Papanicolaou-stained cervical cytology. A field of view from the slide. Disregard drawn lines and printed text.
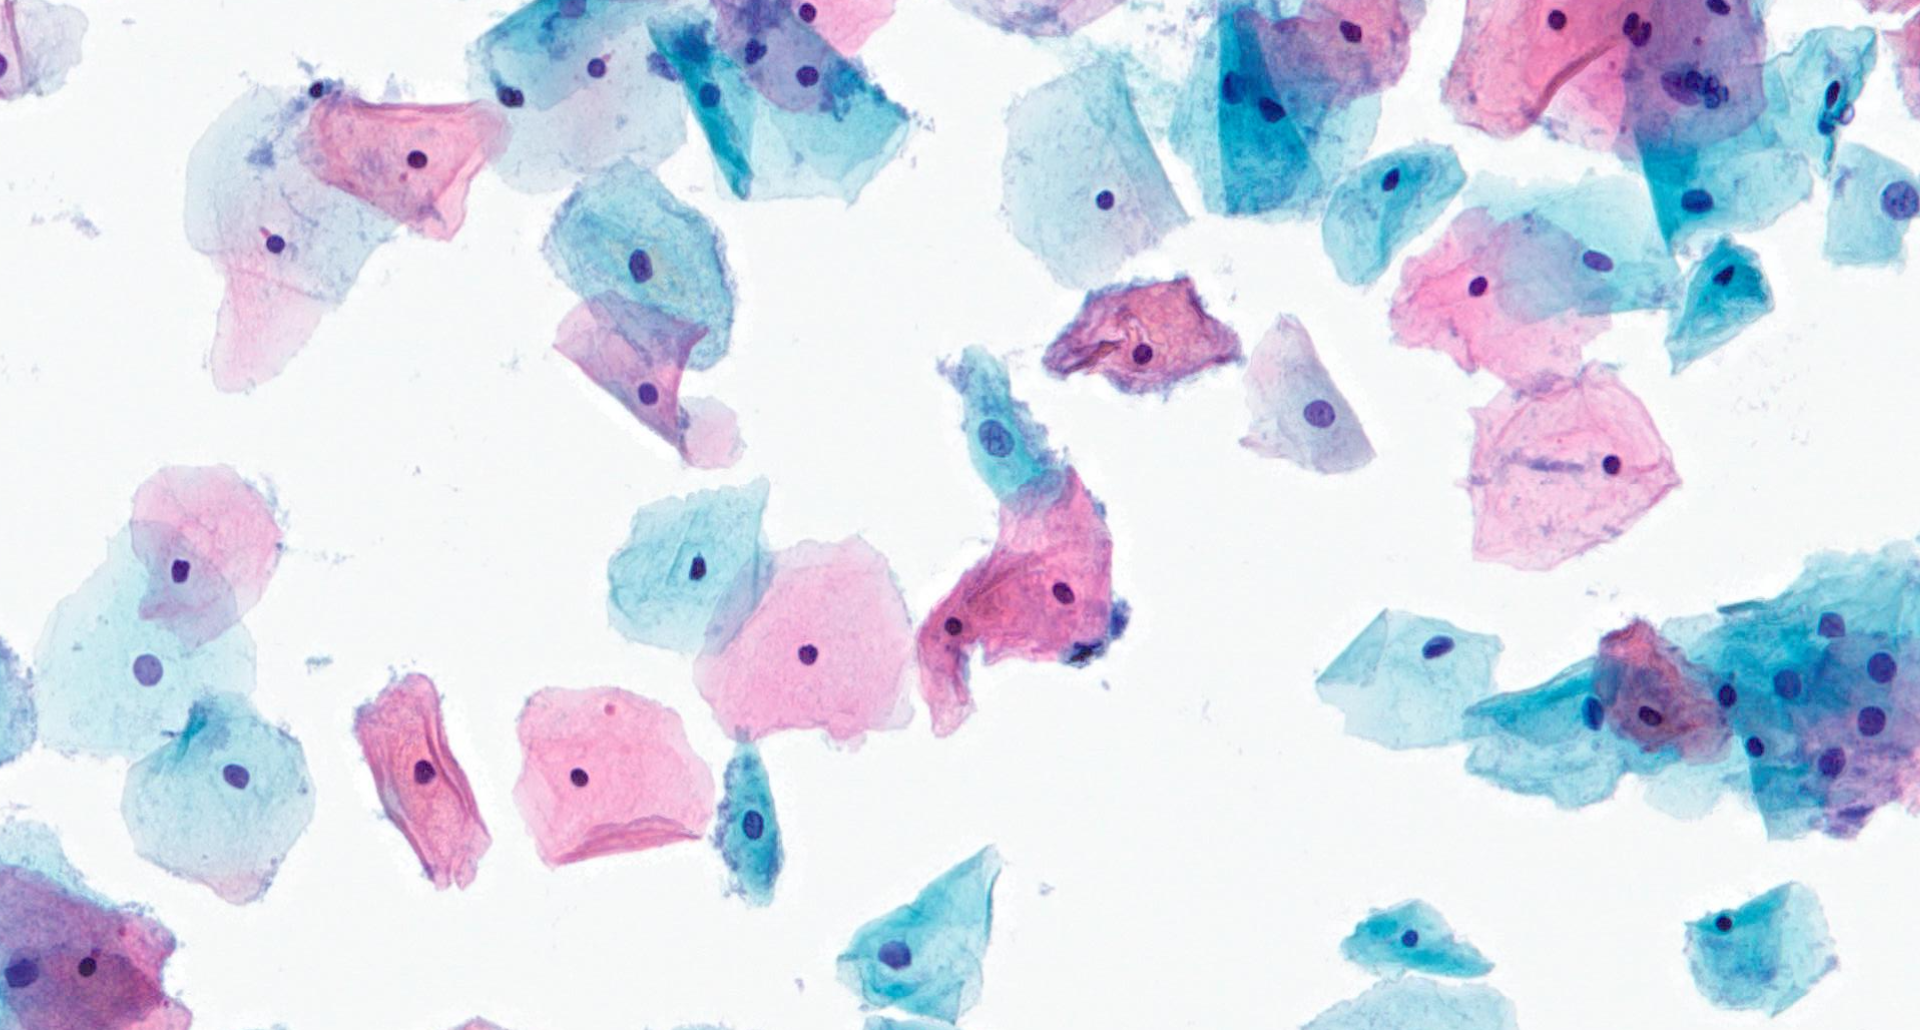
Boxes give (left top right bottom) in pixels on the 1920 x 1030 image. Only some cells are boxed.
Superficial squamous cell(s) at (11 518 291 771)
Superficial squamous cell(s) at (131 31 521 415)
Superficial squamous cell(s) at (311 645 717 967)
Superficial squamous cell(s) at (528 128 774 464)
Intermediate squamous cell(s) at (683 735 805 924)
Intermediate squamous cell(s) at (803 839 1044 1030)
Squamous metaplasia at (900 327 1087 525)
Superficial squamous cell(s) at (947 58 1220 309)
Superficial squamous cell(s) at (1211 293 1399 512)
Superficial squamous cell(s) at (1293 579 1543 785)